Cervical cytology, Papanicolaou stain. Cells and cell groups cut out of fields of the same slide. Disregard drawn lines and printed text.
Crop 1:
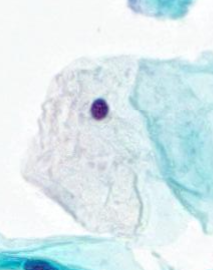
Seen here: superficial squamous cell(s) (category: normal cellular component).
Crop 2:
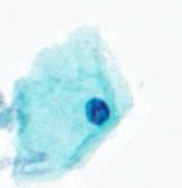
The finding here is ASC-US.
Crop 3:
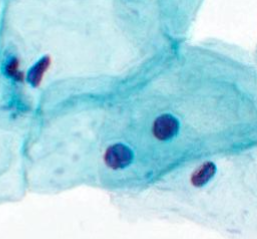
ASC-US.
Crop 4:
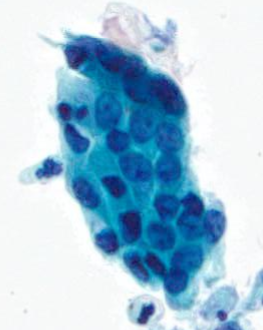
Endocervical glandular cell(s). Category: normal cellular component.